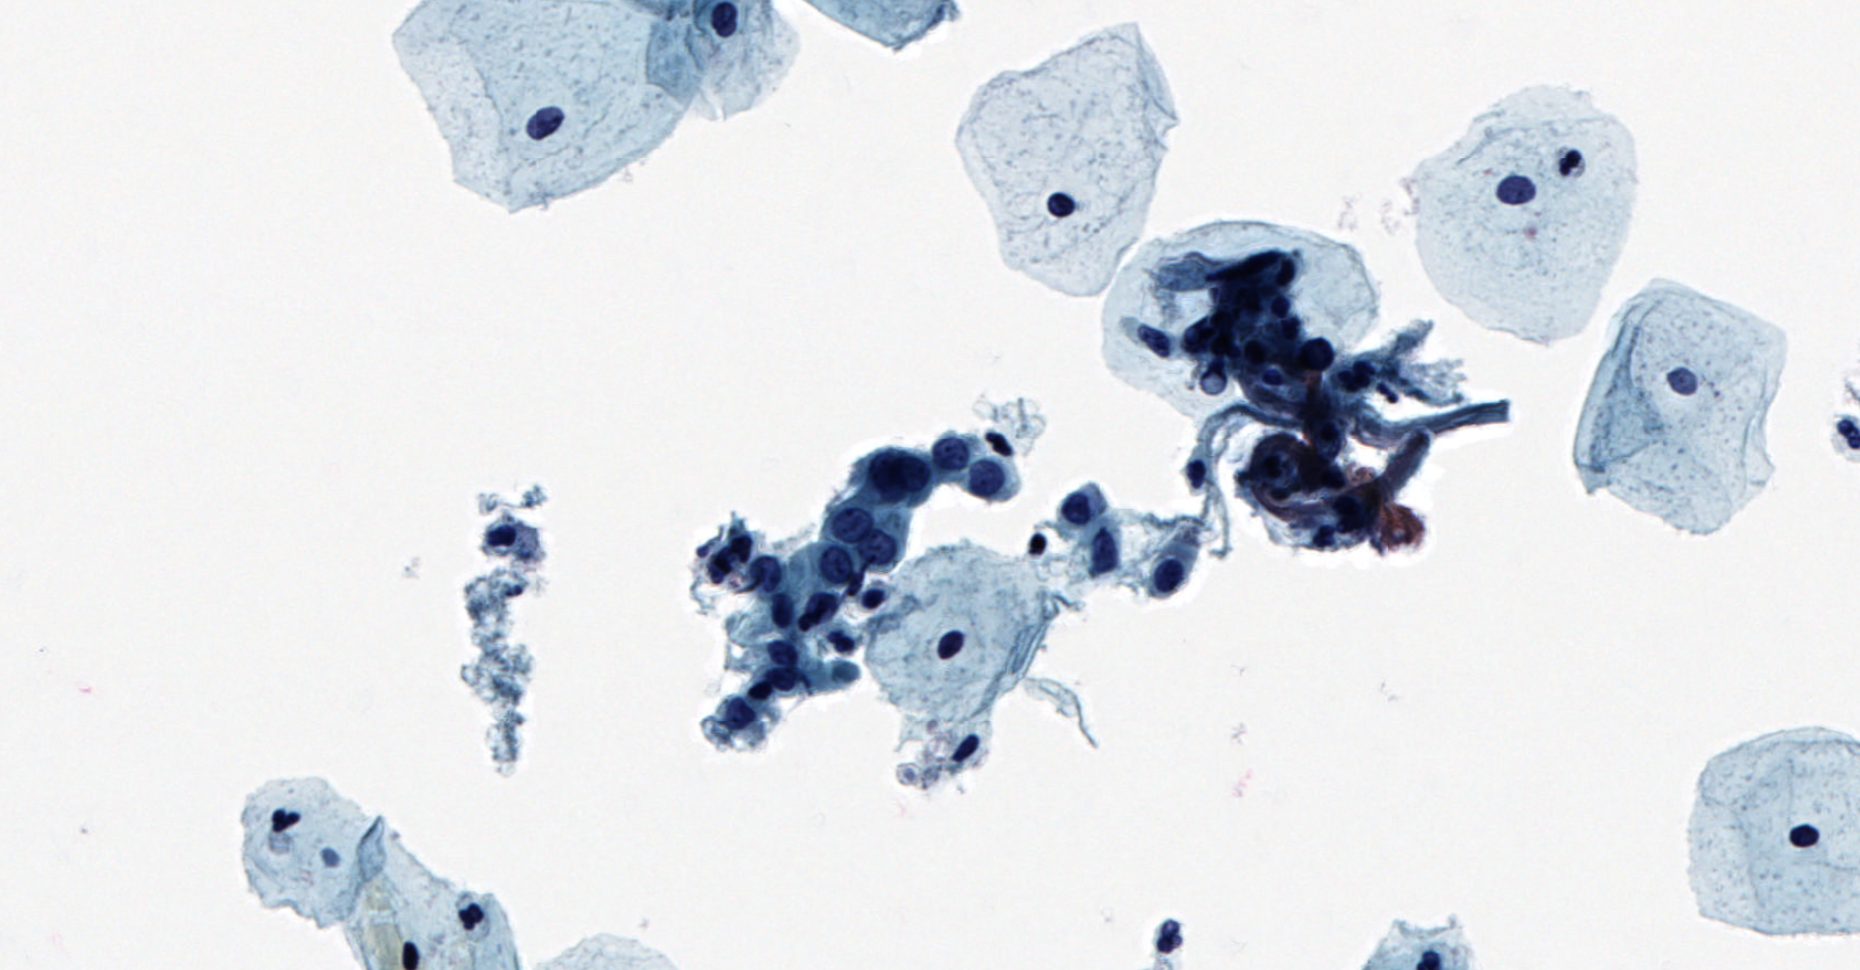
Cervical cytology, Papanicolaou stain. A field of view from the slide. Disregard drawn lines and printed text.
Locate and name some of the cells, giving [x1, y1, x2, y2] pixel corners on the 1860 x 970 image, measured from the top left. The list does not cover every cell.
- [214, 794, 553, 969]: superficial squamous cell(s)
- [352, 0, 852, 250]: intermediate squamous cell(s)
- [441, 480, 629, 626]: squamous cell(s) with repair
- [653, 386, 1235, 757]: squamous metaplasia
- [911, 21, 1202, 324]: superficial squamous cell(s)
- [1101, 836, 1263, 960]: polymorphonuclear neutrophil(s)
- [1392, 69, 1808, 580]: intermediate squamous cell(s)
- [1665, 689, 1860, 941]: superficial squamous cell(s)